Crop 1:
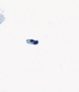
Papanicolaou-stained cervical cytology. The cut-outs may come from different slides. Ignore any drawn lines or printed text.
Polymorphonuclear neutrophil(s).
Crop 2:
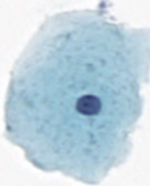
This shows intermediate squamous cell(s).
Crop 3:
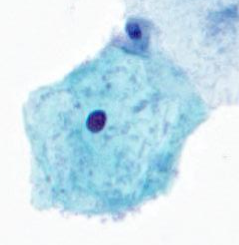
Read as superficial squamous cell(s).